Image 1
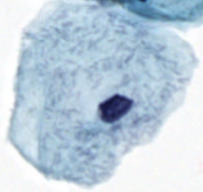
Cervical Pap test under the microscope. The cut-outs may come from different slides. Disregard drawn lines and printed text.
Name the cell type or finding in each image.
This shows superficial squamous cell(s).
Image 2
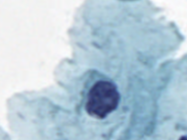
Seen here: intermediate squamous cell(s) (category: normal cellular component).
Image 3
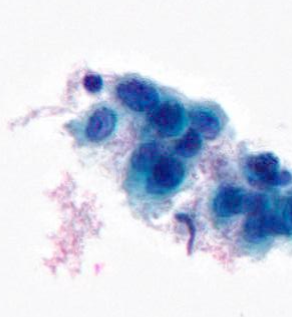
The finding here is HSIL.